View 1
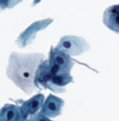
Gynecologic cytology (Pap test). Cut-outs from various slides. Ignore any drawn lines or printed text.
{"finding": "Candida spp.", "category": "organism"}
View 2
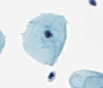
{"finding": "intermediate squamous cell(s)", "category": "normal cellular component"}
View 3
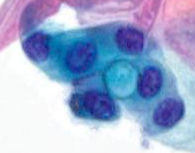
{"finding": "squamous metaplasia", "category": "non-neoplastic finding"}
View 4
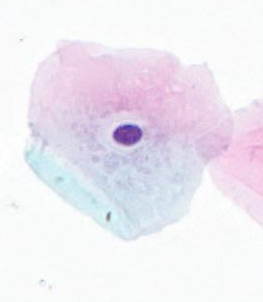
{"finding": "squamous cell(s) with a perinuclear halo"}
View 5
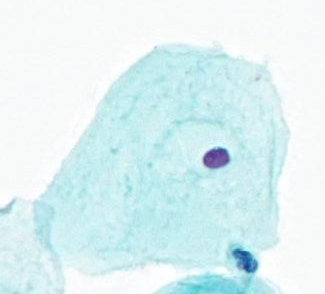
{"finding": "superficial squamous cell(s)", "category": "normal cellular component"}